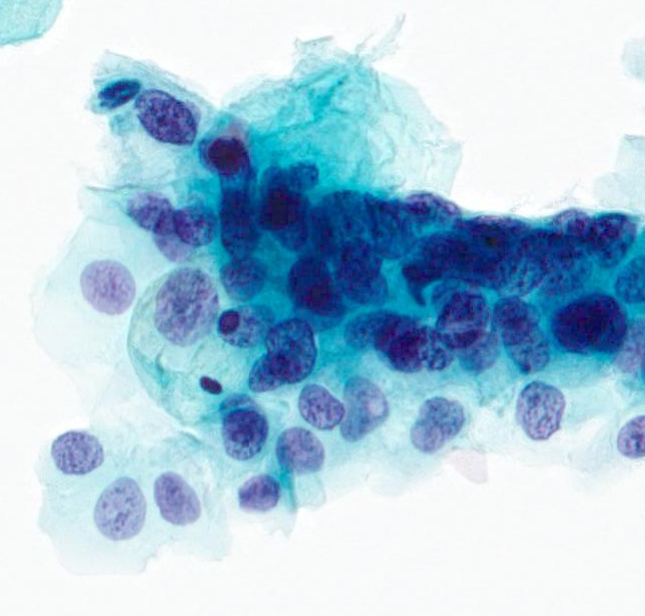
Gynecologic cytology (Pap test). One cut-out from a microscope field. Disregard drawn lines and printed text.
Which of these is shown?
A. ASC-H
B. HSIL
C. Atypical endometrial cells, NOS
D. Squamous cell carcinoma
A. ASC-H